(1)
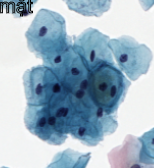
Papanicolaou-stained cervical cytology.
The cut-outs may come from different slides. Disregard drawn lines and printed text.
Interpretation: intermediate squamous cell(s).
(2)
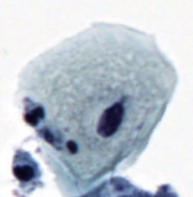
This shows superficial squamous cell(s).
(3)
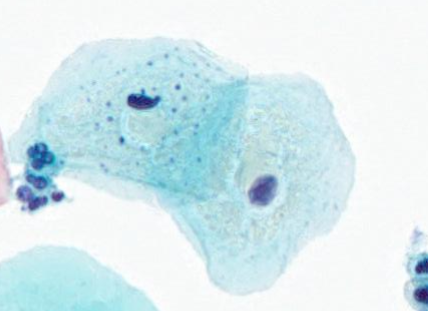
Interpretation: intermediate squamous cell(s).